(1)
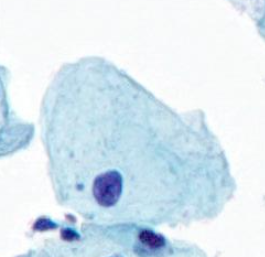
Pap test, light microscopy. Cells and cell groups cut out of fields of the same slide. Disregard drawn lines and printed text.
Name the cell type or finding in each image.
Read as intermediate squamous cell(s).
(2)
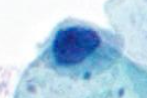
Read as ASC-H.
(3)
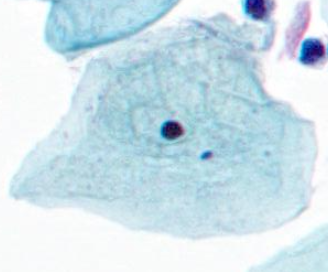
Superficial squamous cell(s). Category: normal cellular component.
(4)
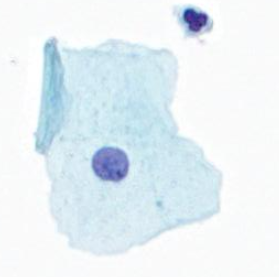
The finding here is intermediate squamous cell(s).
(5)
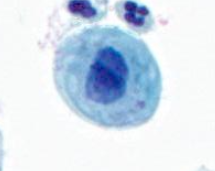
ASC-H.
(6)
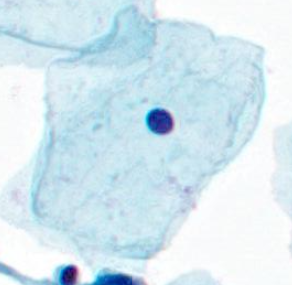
Read as superficial squamous cell(s).